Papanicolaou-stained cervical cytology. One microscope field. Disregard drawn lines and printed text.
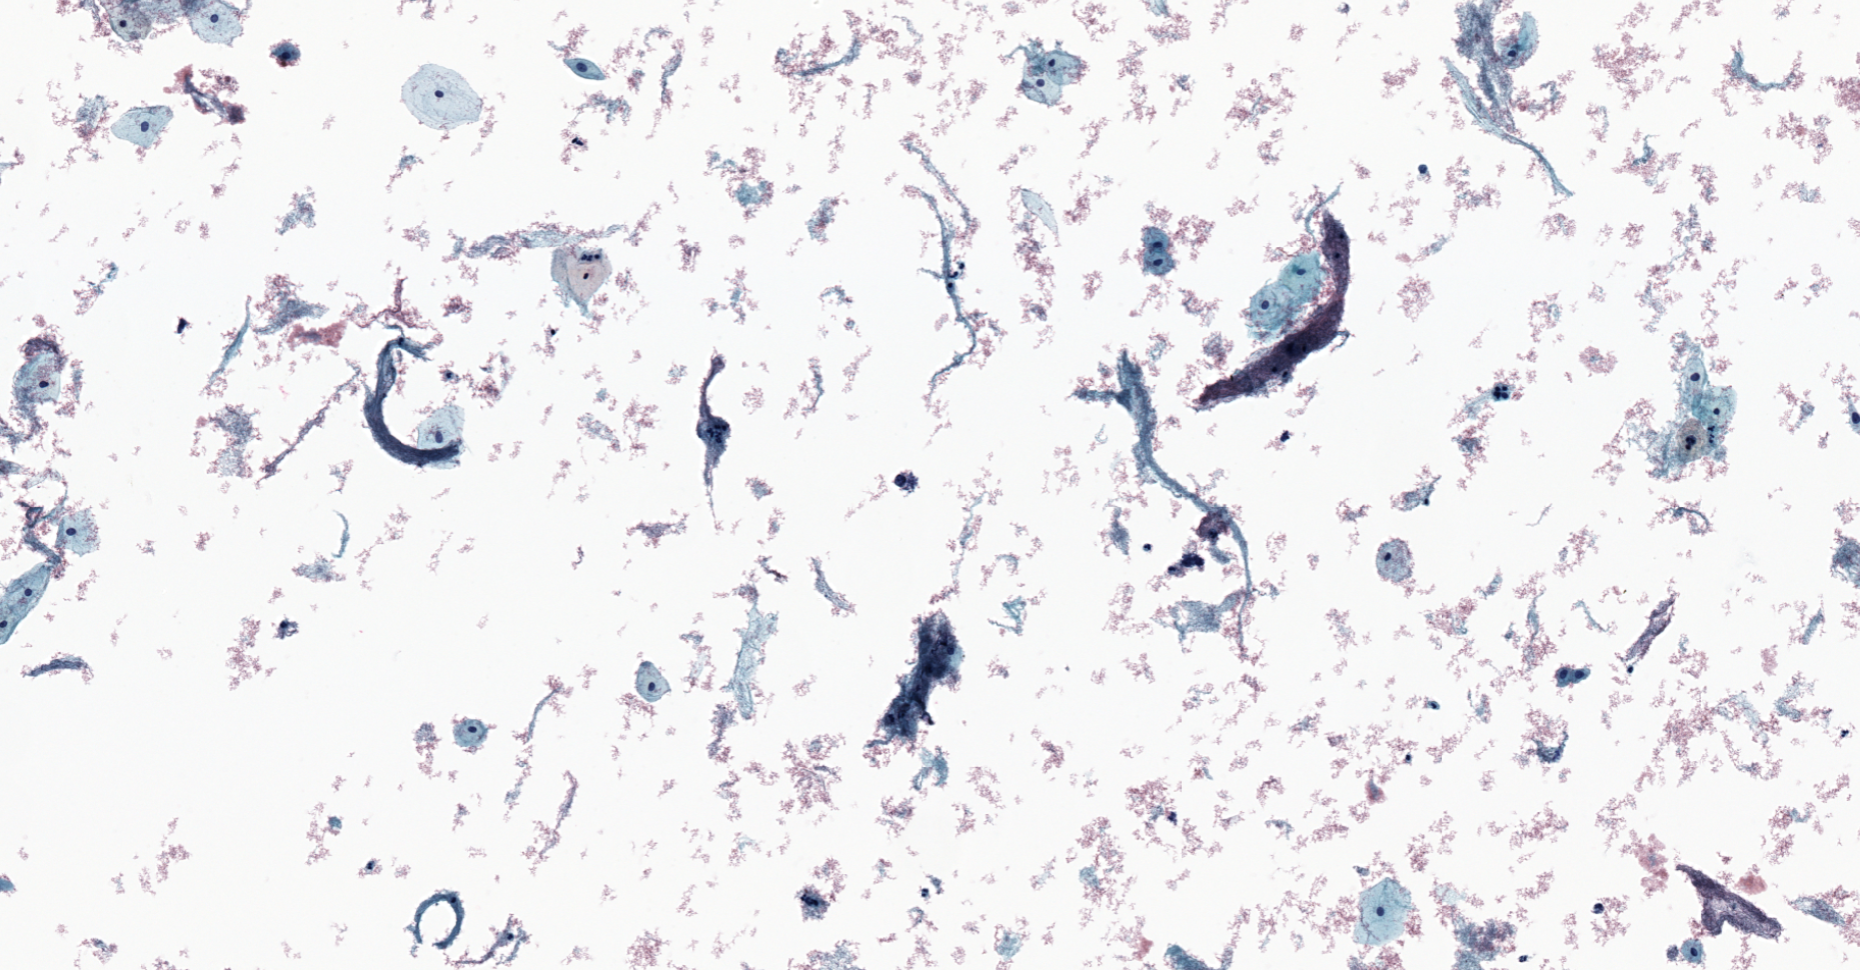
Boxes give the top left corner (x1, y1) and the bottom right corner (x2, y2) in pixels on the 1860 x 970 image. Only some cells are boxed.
1. Squamous metaplasia: x1=551, y1=44, x2=637, y2=107
2. Squamous metaplasia: x1=1532, y1=645, x2=1603, y2=714